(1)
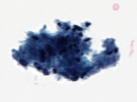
Cervical cytology, Papanicolaou stain.
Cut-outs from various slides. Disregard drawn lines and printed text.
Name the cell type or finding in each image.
The finding here is neutrophil(s).
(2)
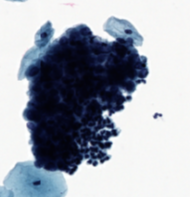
Read as atypical glandular cells, favor neoplastic (AGC-FN).
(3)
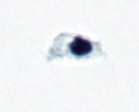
Read as neutrophil(s).
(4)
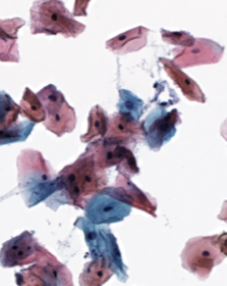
Interpretation: fungal organisms morphologically consistent with Candida spp.
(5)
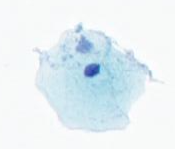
Intermediate squamous cell(s). Category: normal cellular component.
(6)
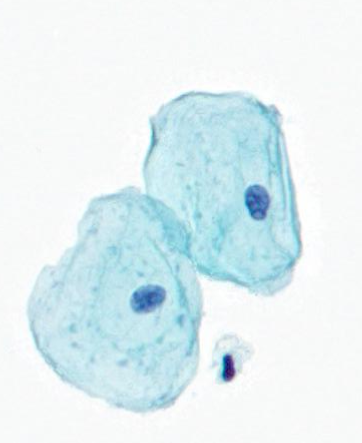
This shows intermediate squamous cell(s).
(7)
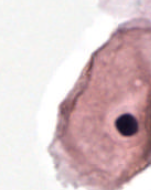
Read as superficial squamous cell(s).
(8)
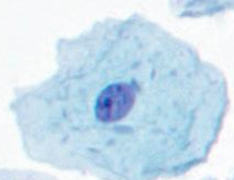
This shows intermediate squamous cell(s).